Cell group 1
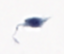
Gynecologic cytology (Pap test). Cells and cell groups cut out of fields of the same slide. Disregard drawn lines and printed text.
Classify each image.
The finding here is endocervical glandular cell(s).
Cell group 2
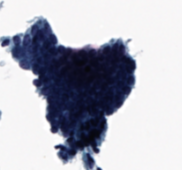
The finding here is endocervical glandular cell(s).
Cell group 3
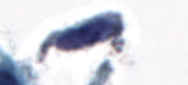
Endocervical glandular cell(s).
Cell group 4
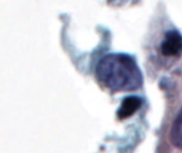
Interpretation: endocervical glandular cell(s).
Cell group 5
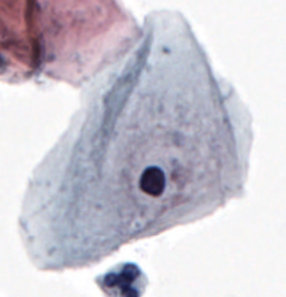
The finding here is superficial squamous cell(s).
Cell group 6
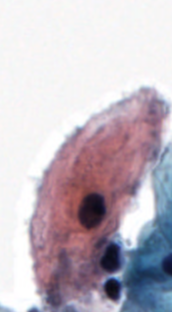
Interpretation: superficial squamous cell(s).